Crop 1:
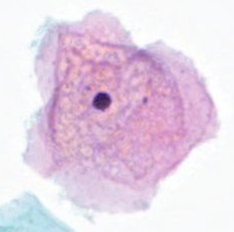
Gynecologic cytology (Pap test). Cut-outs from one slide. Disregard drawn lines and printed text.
Finding: superficial squamous cell(s)
Category: normal cellular component
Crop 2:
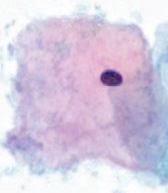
Finding: superficial squamous cell(s)
Category: normal cellular component
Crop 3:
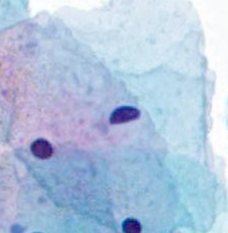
Finding: superficial squamous cell(s)
Category: normal cellular component
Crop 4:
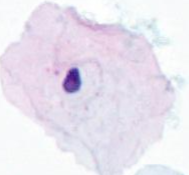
Finding: superficial squamous cell(s)
Category: normal cellular component
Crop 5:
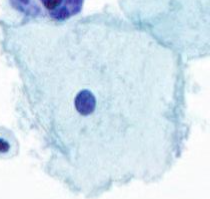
Finding: superficial squamous cell(s)
Category: normal cellular component
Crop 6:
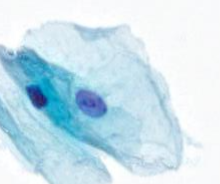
Finding: intermediate squamous cell(s)
Category: normal cellular component
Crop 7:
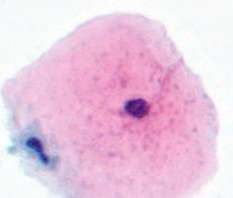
Finding: superficial squamous cell(s)
Category: normal cellular component
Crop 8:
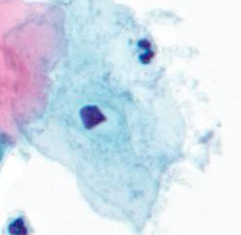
Finding: superficial squamous cell(s)
Category: normal cellular component